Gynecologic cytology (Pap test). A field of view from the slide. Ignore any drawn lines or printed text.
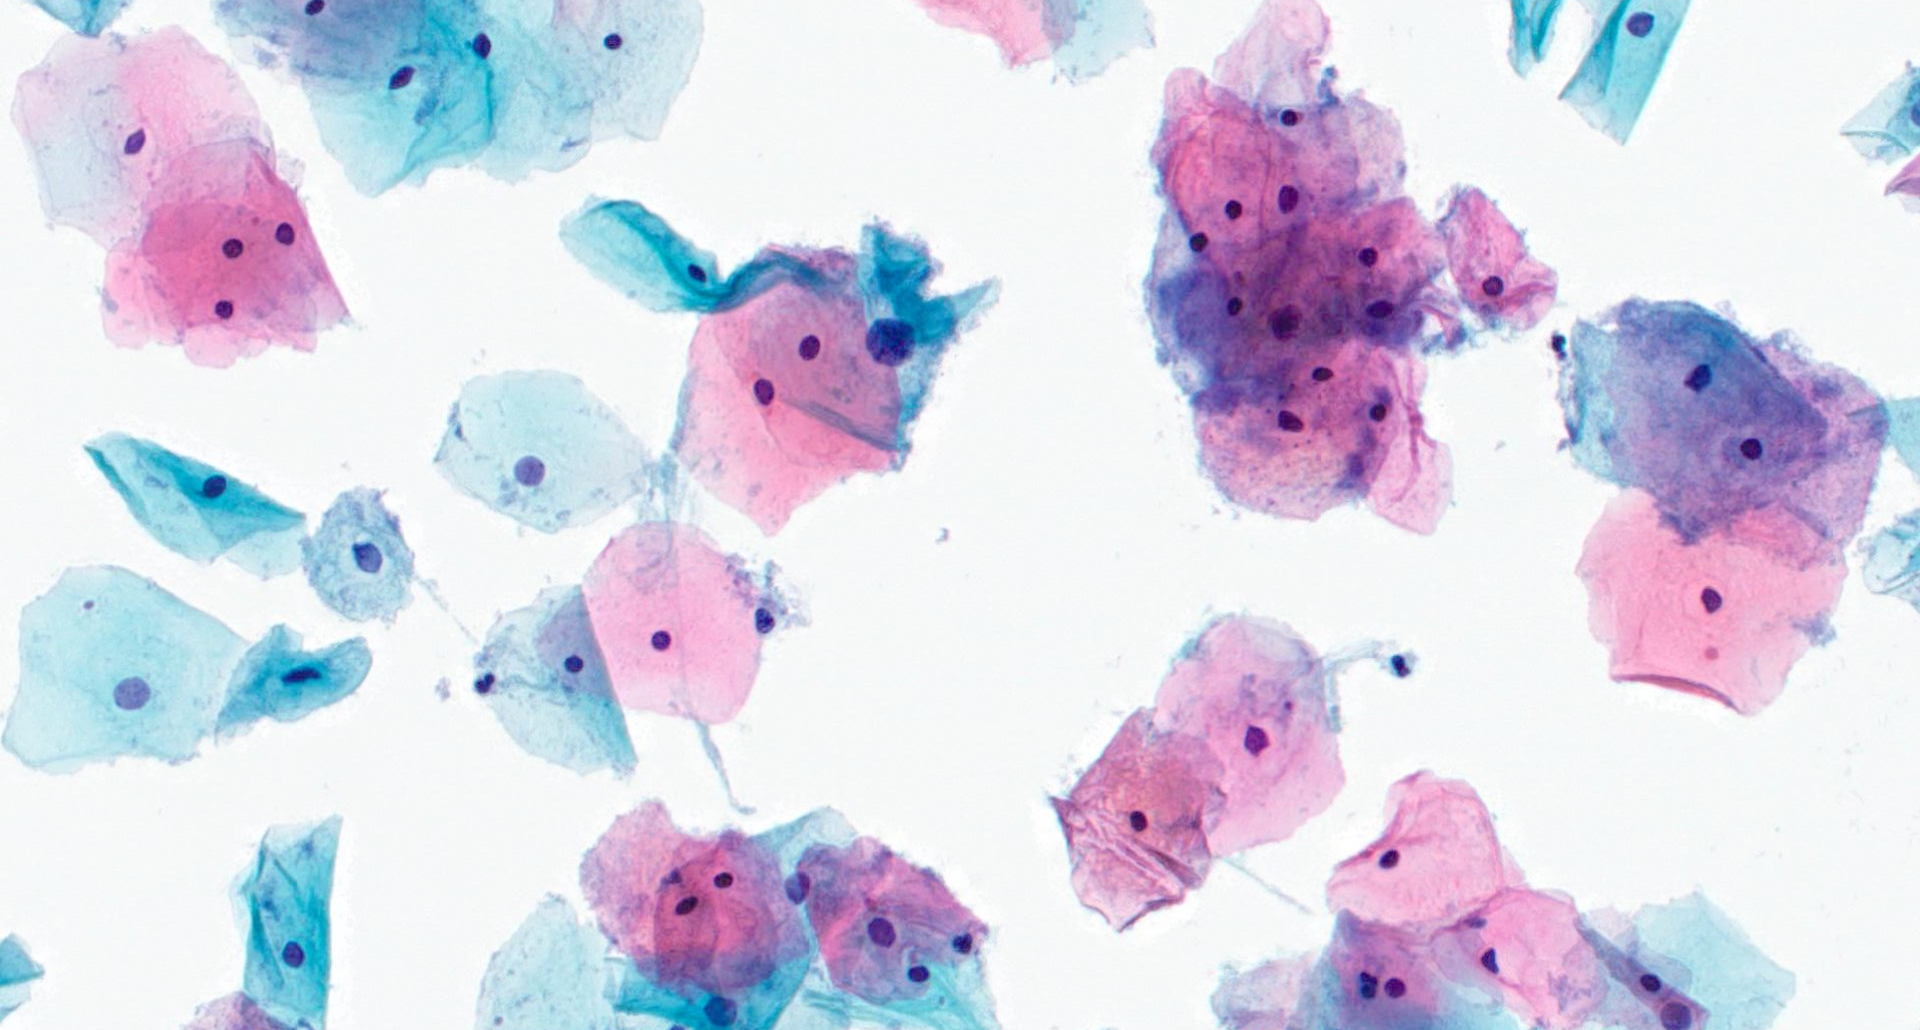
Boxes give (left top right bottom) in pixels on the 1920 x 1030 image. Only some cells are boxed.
- (0 2 408 385): superficial squamous cell(s)
- (7 566 268 785): intermediate squamous cell(s)
- (207 620 381 737): superficial squamous cell(s)
- (210 803 390 1030): superficial squamous cell(s)
- (293 473 447 622): shift in flora suggestive of bacterial vaginosis
- (406 345 686 532): intermediate squamous cell(s)
- (444 512 817 789): superficial squamous cell(s)
- (695 164 986 471): superficial squamous cell(s)
- (981 568 1390 954): superficial squamous cell(s)
- (1110 6 1570 559): superficial squamous cell(s)
- (1545 261 1897 746): superficial squamous cell(s)